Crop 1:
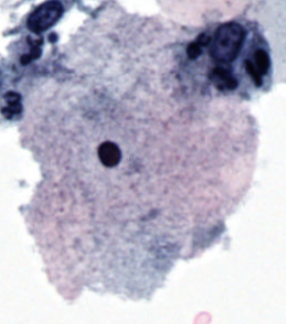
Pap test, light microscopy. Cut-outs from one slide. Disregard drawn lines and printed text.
Finding: Gardnerella vaginalis (shift in flora suggestive of bacterial vaginosis)
Category: organism
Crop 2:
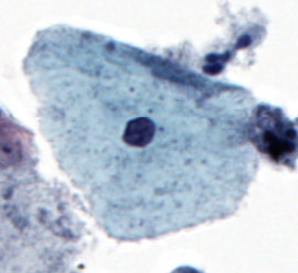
Finding: intermediate squamous cell(s)
Category: normal cellular component